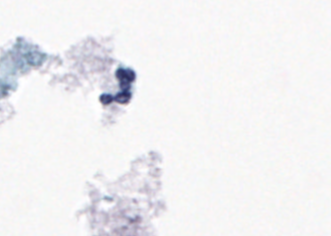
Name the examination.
Gynecologic cytology (Pap test).
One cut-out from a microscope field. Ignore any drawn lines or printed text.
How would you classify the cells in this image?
Neutrophil(s).